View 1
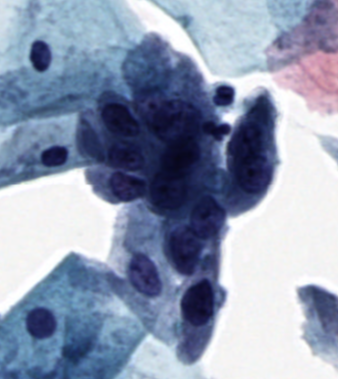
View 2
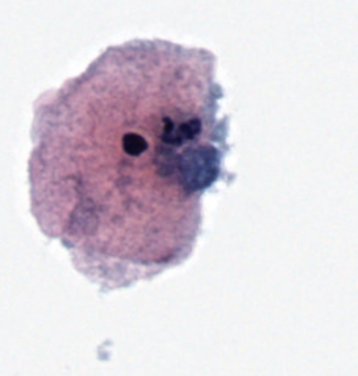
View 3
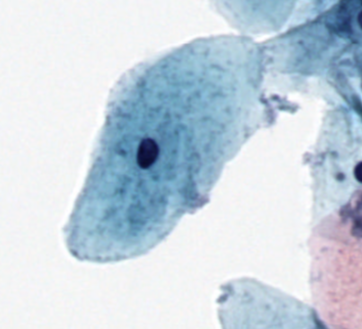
Gynecologic cytology (Pap test).
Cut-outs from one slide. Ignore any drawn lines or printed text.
View 1: endocervical cell(s)
View 2: Gardnerella vaginalis (shift in flora suggestive of bacterial vaginosis)
View 3: superficial squamous cell(s)